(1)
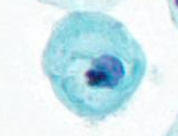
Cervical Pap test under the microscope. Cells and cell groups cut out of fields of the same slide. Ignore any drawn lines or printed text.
This shows squamous metaplasia.
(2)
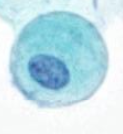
The finding here is squamous metaplasia.
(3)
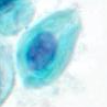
Read as squamous metaplasia.
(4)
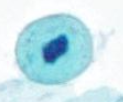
Interpretation: squamous metaplasia.
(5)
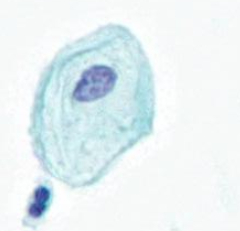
This shows squamous metaplasia.
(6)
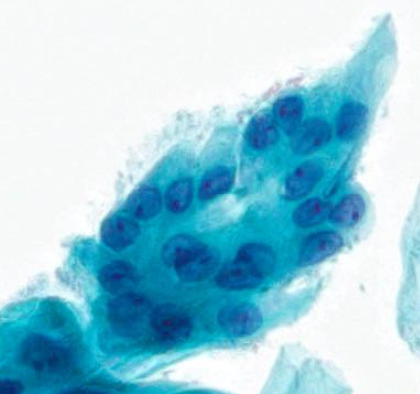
The finding here is squamous metaplasia.